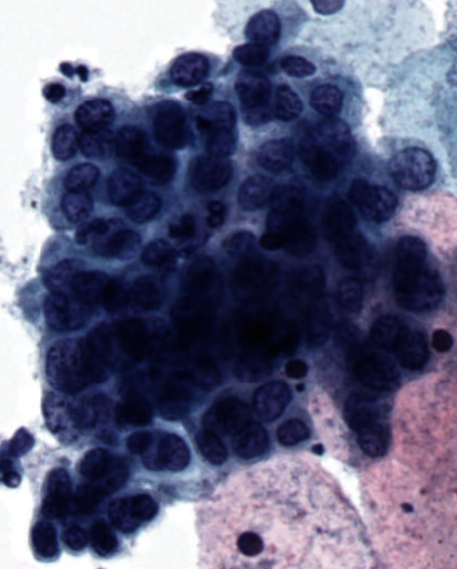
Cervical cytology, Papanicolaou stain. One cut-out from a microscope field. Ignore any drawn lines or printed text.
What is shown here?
The finding here is high-grade squamous intraepithelial lesion (HSIL).